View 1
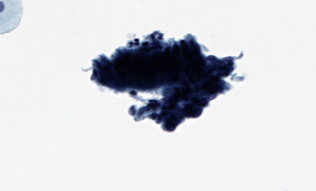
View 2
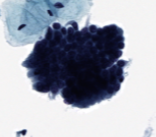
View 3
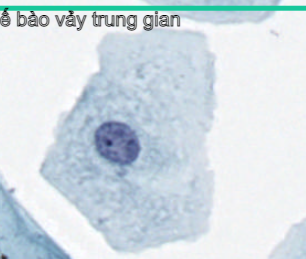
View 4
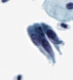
Gynecologic cytology (Pap test).
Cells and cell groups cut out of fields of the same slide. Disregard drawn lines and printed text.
View 1: endocervical cell(s)
View 2: endocervical cell(s)
View 3: intermediate squamous cell(s)
View 4: endocervical cell(s)